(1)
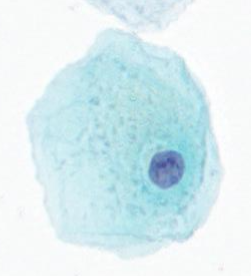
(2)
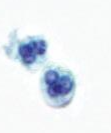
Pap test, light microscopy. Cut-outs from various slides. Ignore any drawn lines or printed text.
Image 1: intermediate squamous cell(s)
Image 2: neutrophil(s)